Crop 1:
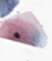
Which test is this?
Pap test, light microscopy.
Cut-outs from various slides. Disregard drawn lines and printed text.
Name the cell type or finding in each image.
Seen here: superficial squamous cell(s) (category: normal cellular component).
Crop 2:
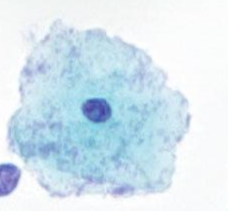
The finding here is intermediate squamous cell(s).